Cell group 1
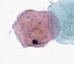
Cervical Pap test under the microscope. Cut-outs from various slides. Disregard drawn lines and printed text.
{"finding": "superficial squamous cell(s)", "category": "normal cellular component"}
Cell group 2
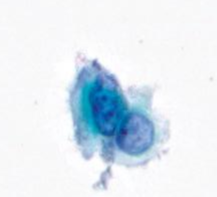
{"finding": "HSIL", "category": "epithelial cell abnormality, squamous"}
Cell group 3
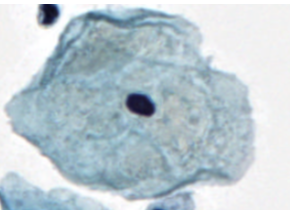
{"finding": "superficial squamous cell(s)", "category": "normal cellular component"}
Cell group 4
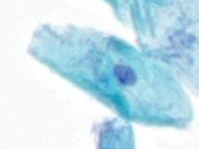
{"finding": "intermediate squamous cell(s)", "category": "normal cellular component"}
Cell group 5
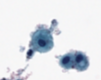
{"finding": "parabasal cell(s)", "category": "normal cellular component"}